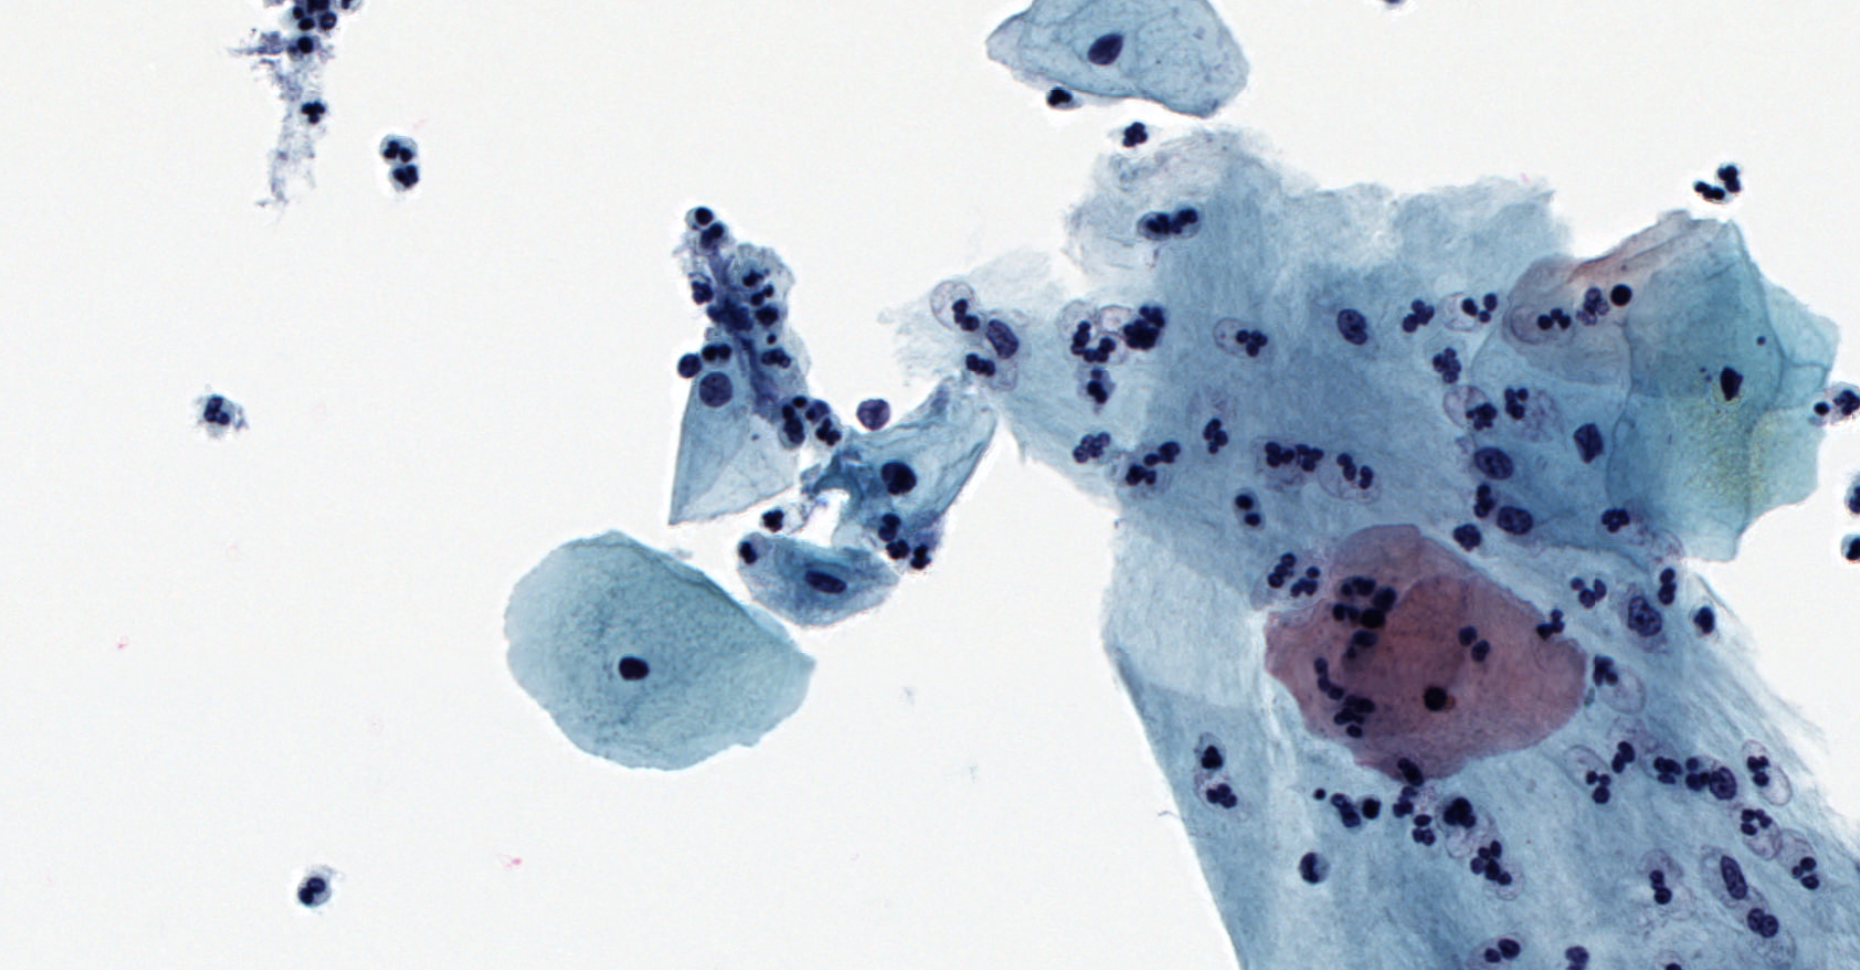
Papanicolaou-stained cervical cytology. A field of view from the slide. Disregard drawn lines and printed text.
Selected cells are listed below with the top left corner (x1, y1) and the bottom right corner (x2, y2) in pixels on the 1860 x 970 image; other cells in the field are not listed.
Superficial squamous cell(s) at x1=413, y1=528, x2=824, y2=827
Intermediate squamous cell(s) at x1=520, y1=248, x2=846, y2=521
Intermediate squamous cell(s) at x1=791, y1=362, x2=1071, y2=578
Intermediate squamous cell(s) at x1=944, y1=0, x2=1252, y2=189
Superficial squamous cell(s) at x1=1252, y1=486, x2=1633, y2=842